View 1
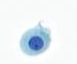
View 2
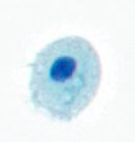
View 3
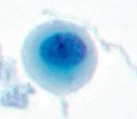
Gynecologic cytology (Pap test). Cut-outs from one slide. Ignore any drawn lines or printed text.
View 1: parabasal cell(s)
View 2: parabasal cell(s)
View 3: parabasal cell(s)